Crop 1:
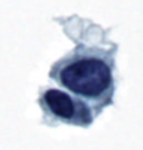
Papanicolaou-stained cervical cytology.
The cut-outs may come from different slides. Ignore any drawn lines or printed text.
This shows HSIL.
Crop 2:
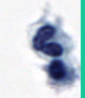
Interpretation: polymorphonuclear neutrophil(s).
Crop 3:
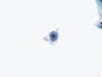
This shows Trichomonas vaginalis.